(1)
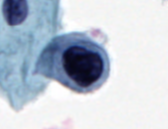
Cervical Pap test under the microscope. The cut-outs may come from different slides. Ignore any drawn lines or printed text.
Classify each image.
The finding here is HSIL.
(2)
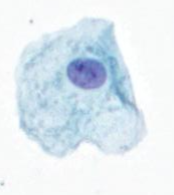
Read as intermediate squamous cell(s).
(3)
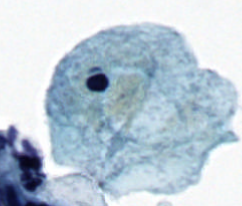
The finding here is superficial squamous cell(s).
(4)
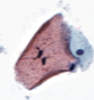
Read as superficial squamous cell(s).
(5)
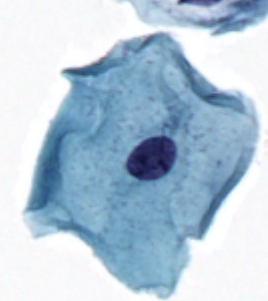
Read as intermediate squamous cell(s).